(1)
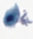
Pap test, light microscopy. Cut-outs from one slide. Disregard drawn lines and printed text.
Finding: squamous metaplasia
Category: non-neoplastic finding
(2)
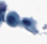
Finding: squamous metaplasia
Category: non-neoplastic finding
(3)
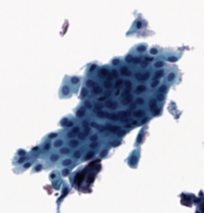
Finding: squamous metaplasia
Category: non-neoplastic finding
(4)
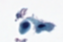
Finding: squamous metaplasia
Category: non-neoplastic finding